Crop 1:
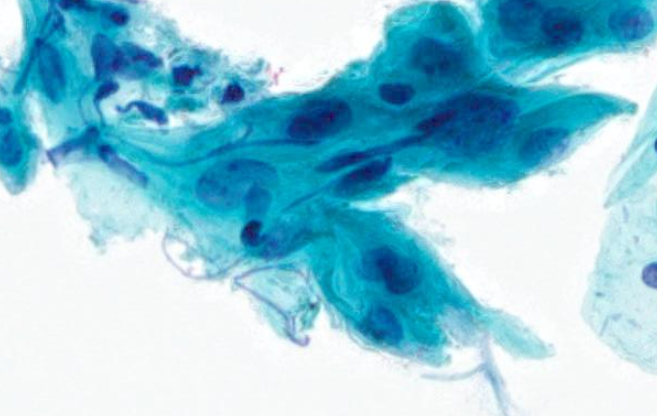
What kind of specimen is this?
Gynecologic cytology (Pap test).
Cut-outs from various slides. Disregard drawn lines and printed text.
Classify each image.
Interpretation: squamous metaplasia.
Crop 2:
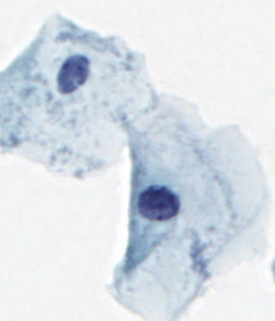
Intermediate squamous cell(s). Category: normal cellular component.